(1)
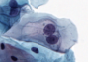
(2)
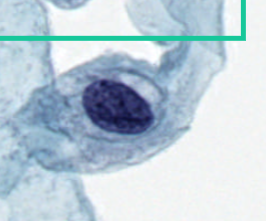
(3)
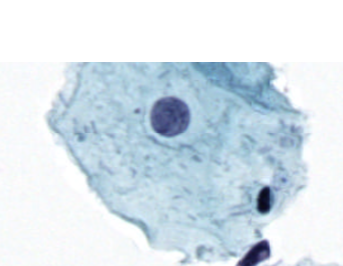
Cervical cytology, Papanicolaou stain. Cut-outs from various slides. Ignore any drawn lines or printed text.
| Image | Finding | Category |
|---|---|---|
| 1 | LSIL | epithelial cell abnormality, squamous |
| 2 | LSIL | epithelial cell abnormality, squamous |
| 3 | intermediate squamous cell(s) | normal cellular component |